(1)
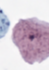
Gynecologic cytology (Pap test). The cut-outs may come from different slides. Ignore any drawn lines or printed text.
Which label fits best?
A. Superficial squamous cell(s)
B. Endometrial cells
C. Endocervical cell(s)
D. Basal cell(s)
A. Superficial squamous cell(s)
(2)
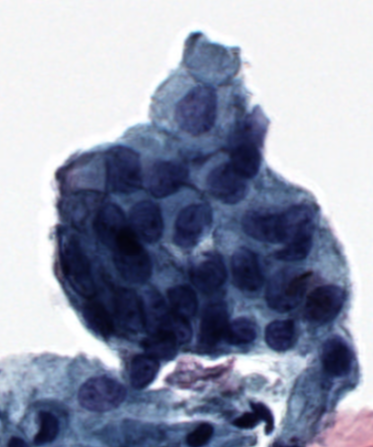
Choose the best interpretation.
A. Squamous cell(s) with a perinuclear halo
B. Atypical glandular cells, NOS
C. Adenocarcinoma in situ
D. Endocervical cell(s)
D. Endocervical cell(s)
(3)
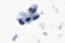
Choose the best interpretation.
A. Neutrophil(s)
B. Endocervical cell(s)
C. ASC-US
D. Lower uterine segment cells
A. Neutrophil(s)